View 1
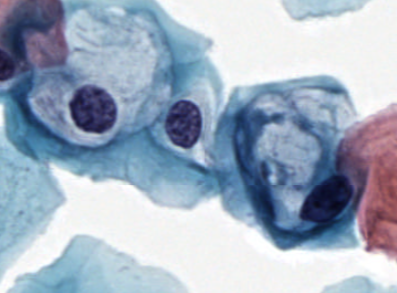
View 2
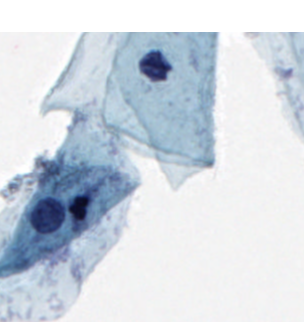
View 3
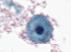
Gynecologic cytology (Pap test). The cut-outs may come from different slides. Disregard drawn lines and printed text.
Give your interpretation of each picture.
View 1: LSIL
View 2: intermediate squamous cell(s)
View 3: squamous metaplasia